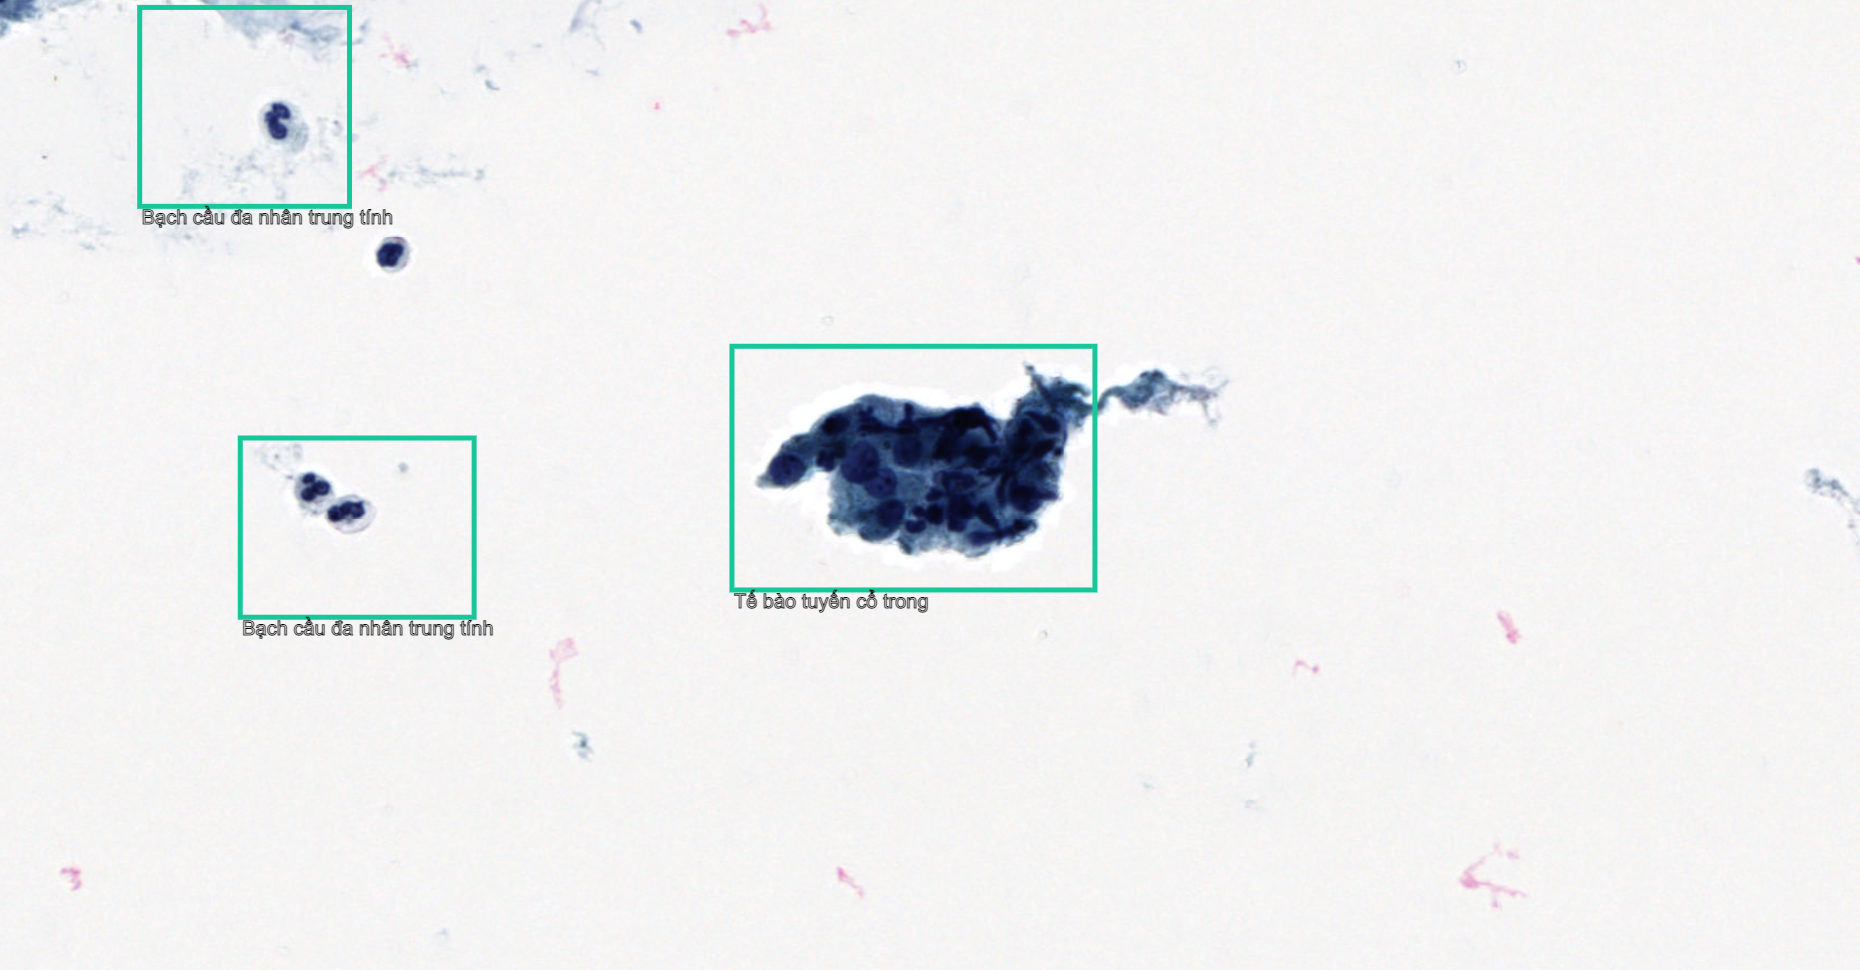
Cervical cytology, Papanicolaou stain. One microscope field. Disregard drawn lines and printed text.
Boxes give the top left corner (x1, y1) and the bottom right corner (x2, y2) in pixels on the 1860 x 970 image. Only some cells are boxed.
Neutrophil(s) at x1=140, y1=7, x2=350, y2=206
Neutrophil(s) at x1=240, y1=438, x2=474, y2=617
Neutrophil(s) at x1=299, y1=171, x2=500, y2=298
Endocervical glandular cell(s) at x1=732, y1=346, x2=1095, y2=590